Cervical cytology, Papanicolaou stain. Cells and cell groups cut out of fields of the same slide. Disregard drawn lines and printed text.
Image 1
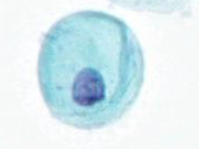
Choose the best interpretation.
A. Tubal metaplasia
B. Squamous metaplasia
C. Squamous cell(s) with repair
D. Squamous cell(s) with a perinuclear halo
C. Squamous cell(s) with repair
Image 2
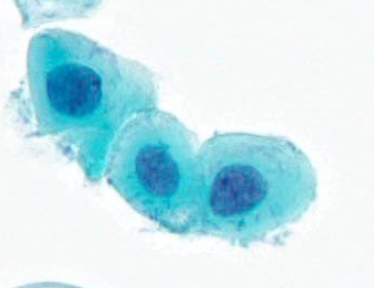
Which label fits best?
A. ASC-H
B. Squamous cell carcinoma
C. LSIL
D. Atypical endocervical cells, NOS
A. ASC-H
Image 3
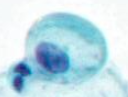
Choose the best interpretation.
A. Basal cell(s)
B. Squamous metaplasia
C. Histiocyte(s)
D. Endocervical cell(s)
B. Squamous metaplasia